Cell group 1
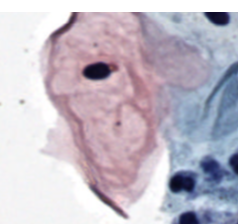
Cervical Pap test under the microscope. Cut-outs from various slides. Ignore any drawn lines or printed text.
This shows superficial squamous cell(s).
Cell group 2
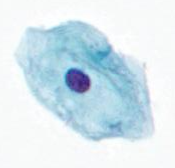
This shows intermediate squamous cell(s).
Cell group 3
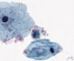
The finding here is Trichomonas vaginalis.
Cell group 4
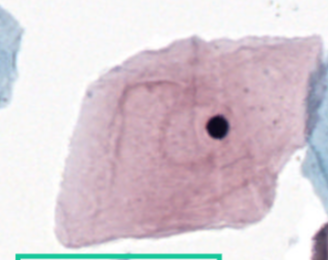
Seen here: superficial squamous cell(s) (category: normal cellular component).
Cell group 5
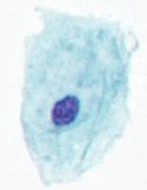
The finding here is intermediate squamous cell(s).
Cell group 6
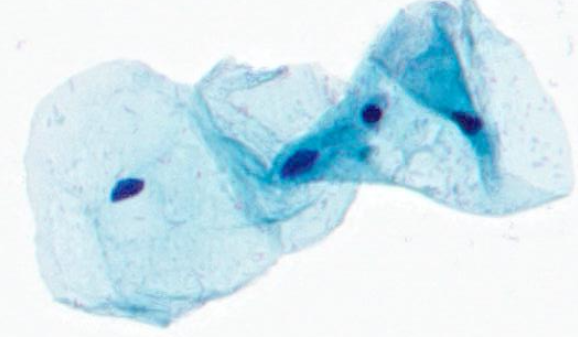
This shows superficial squamous cell(s).
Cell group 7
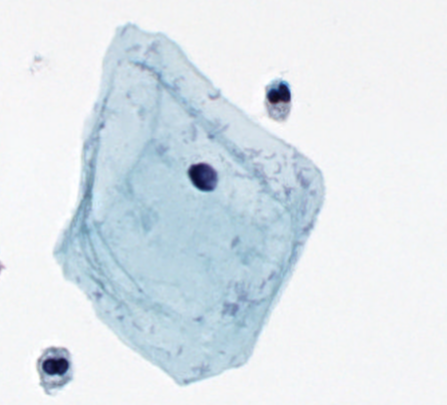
Seen here: superficial squamous cell(s) (category: normal cellular component).
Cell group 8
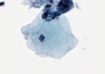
Seen here: intermediate squamous cell(s) (category: normal cellular component).